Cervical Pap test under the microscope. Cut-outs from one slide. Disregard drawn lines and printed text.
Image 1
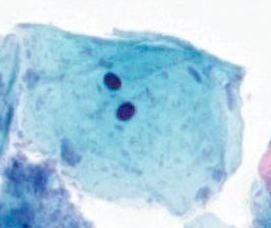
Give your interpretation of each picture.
The finding here is superficial squamous cell(s).
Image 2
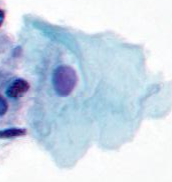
This shows intermediate squamous cell(s).
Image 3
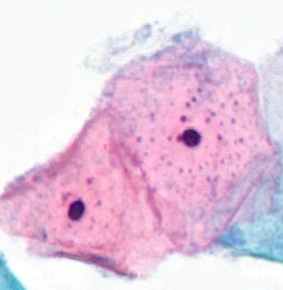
Superficial squamous cell(s). Category: normal cellular component.
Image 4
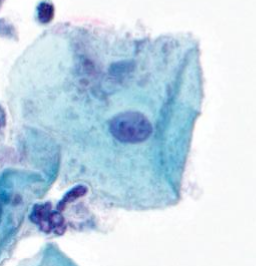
Seen here: intermediate squamous cell(s) (category: normal cellular component).
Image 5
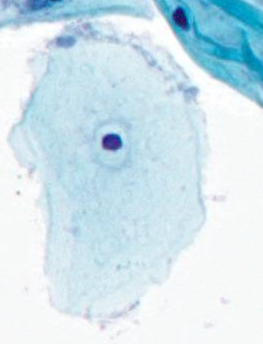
Superficial squamous cell(s). Category: normal cellular component.